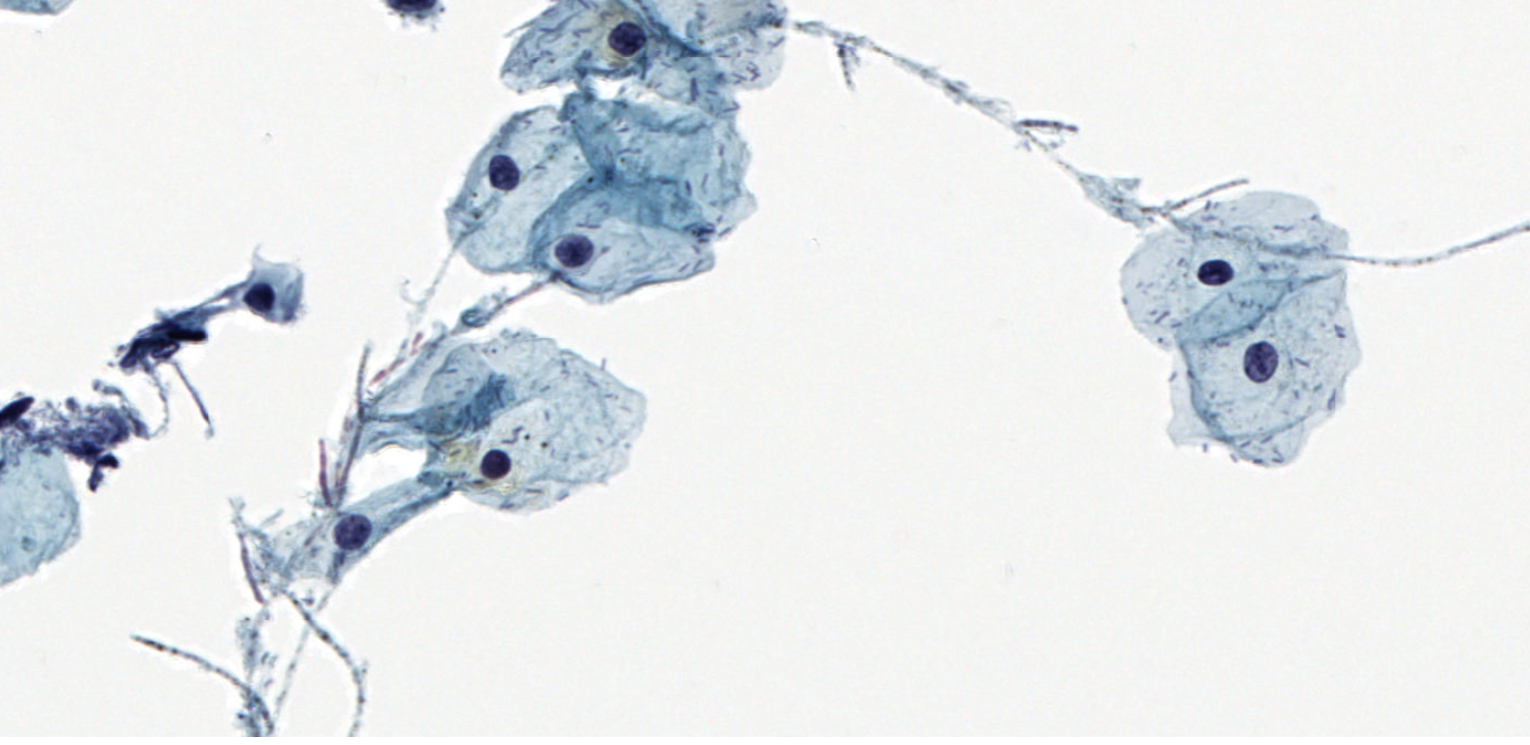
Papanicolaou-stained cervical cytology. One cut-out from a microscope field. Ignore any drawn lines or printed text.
Finding: Candida spp.
Category: organism